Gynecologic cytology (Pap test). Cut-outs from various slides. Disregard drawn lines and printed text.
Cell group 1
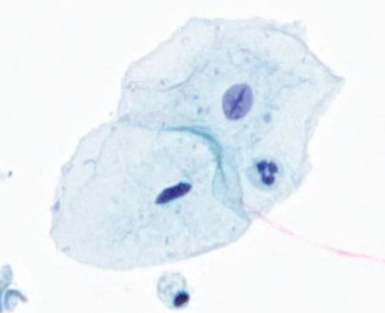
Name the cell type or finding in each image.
Intermediate squamous cell(s). Category: normal cellular component.
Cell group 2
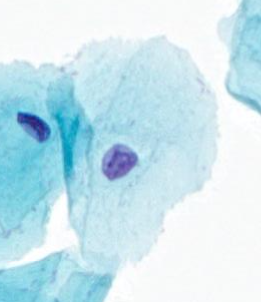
Intermediate squamous cell(s). Category: normal cellular component.
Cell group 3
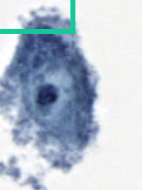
Interpretation: Gardnerella vaginalis.
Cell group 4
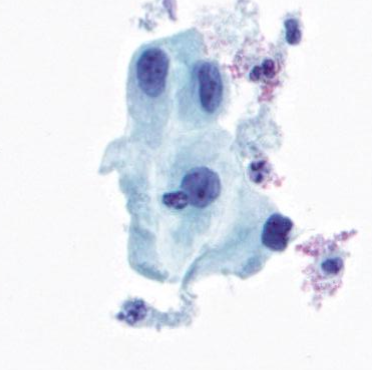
This shows low-grade squamous intraepithelial lesion (LSIL).